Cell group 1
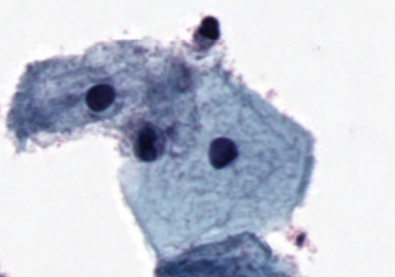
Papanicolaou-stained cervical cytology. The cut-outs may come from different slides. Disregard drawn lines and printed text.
Seen here: superficial squamous cell(s) (category: normal cellular component).
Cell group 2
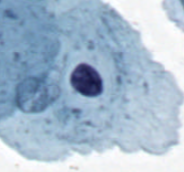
This shows intermediate squamous cell(s).
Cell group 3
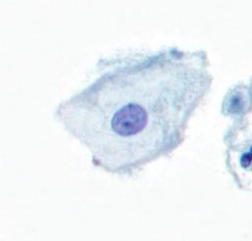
Intermediate squamous cell(s). Category: normal cellular component.
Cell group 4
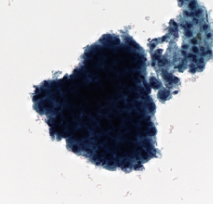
The finding here is high-grade squamous intraepithelial lesion (HSIL).
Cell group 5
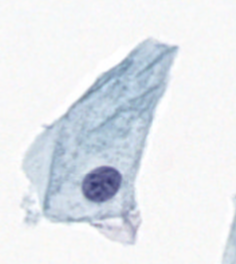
Seen here: intermediate squamous cell(s) (category: normal cellular component).
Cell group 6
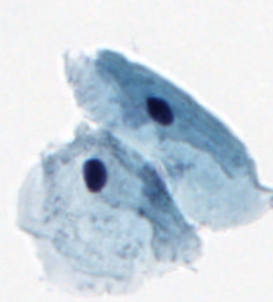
Read as superficial squamous cell(s).
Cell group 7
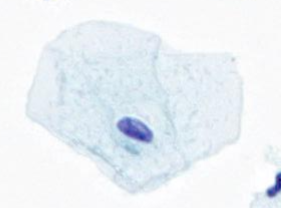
Interpretation: intermediate squamous cell(s).
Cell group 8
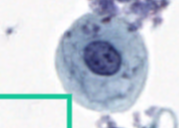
Read as parabasal cell(s).